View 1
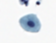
Papanicolaou-stained cervical cytology.
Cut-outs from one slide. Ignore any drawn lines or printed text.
{"finding": "parabasal cell(s)", "category": "normal cellular component"}
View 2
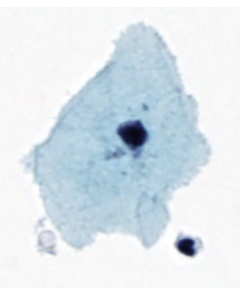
{"finding": "superficial squamous cell(s)", "category": "normal cellular component"}
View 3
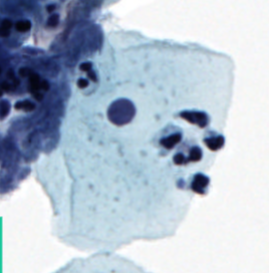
{"finding": "intermediate squamous cell(s)", "category": "normal cellular component"}
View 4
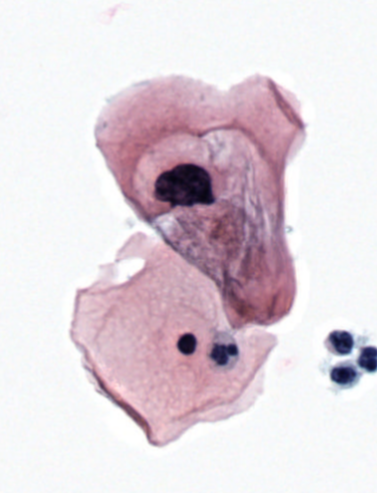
{"finding": "LSIL", "category": "epithelial cell abnormality, squamous"}
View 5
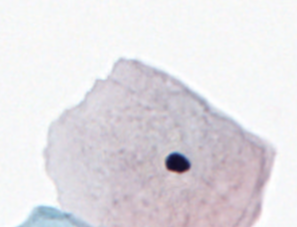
{"finding": "superficial squamous cell(s)", "category": "normal cellular component"}
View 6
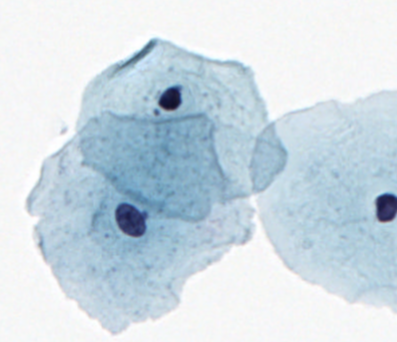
{"finding": "intermediate squamous cell(s)", "category": "normal cellular component"}
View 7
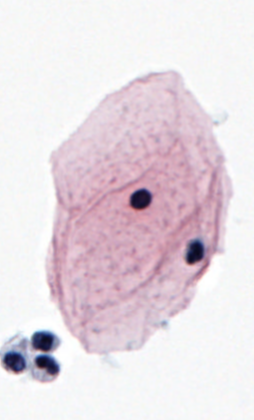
{"finding": "superficial squamous cell(s)", "category": "normal cellular component"}
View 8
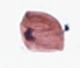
{"finding": "ASC-US", "category": "epithelial cell abnormality, squamous"}